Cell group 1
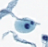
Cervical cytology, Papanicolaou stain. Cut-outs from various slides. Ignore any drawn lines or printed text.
Finding: parabasal cell(s)
Category: normal cellular component
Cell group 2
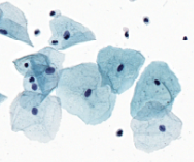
Finding: intermediate squamous cell(s)
Category: normal cellular component
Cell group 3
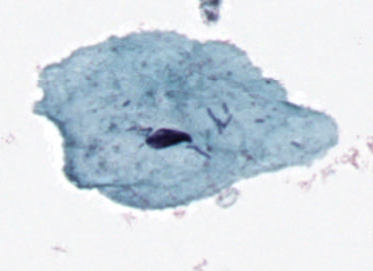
Finding: intermediate squamous cell(s)
Category: normal cellular component
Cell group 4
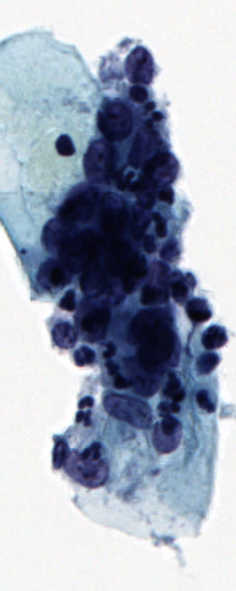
Finding: atypical squamous cells, cannot exclude HSIL (ASC-H)
Category: epithelial cell abnormality, squamous
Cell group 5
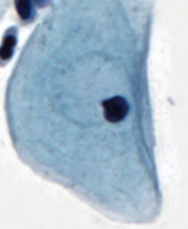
Finding: superficial squamous cell(s)
Category: normal cellular component